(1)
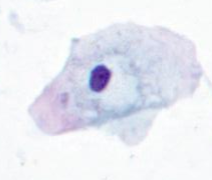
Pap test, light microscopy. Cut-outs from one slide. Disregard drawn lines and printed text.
Interpretation: squamous cell(s) with a perinuclear halo.
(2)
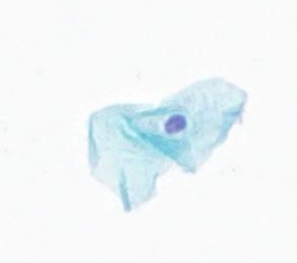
Intermediate squamous cell(s).
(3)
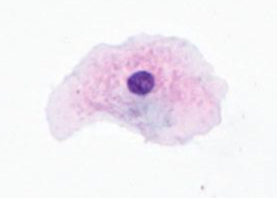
Superficial squamous cell(s). Category: normal cellular component.
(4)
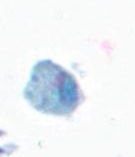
This shows Trichomonas vaginalis.
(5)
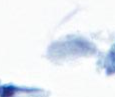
Trichomonas vaginalis. Category: organism.
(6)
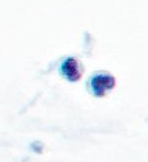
Read as polymorphonuclear neutrophil(s).